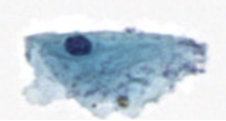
Cervical cytology, Papanicolaou stain.
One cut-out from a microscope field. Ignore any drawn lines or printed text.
{"finding": "superficial squamous cell(s)", "category": "normal cellular component"}